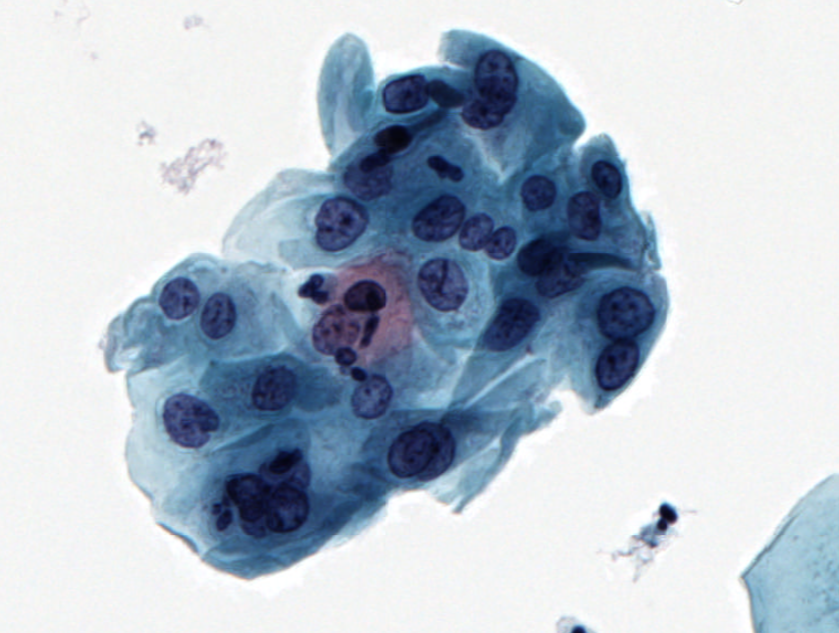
Gynecologic cytology (Pap test).
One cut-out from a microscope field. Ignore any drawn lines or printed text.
This shows atypical squamous cells of undetermined significance (ASC-US).